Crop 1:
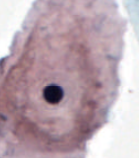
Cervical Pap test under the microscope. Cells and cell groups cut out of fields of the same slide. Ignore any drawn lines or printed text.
Finding: superficial squamous cell(s)
Category: normal cellular component
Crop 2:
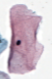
Finding: superficial squamous cell(s)
Category: normal cellular component
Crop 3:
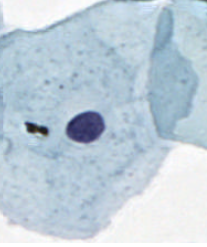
Finding: intermediate squamous cell(s)
Category: normal cellular component
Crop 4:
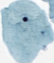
Finding: superficial squamous cell(s)
Category: normal cellular component